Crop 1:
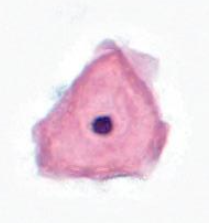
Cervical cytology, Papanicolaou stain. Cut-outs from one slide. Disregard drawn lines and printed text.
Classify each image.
Superficial squamous cell(s).
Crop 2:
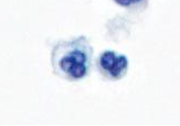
Neutrophil(s).
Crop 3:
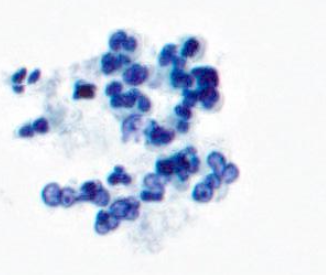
The finding here is neutrophil(s).
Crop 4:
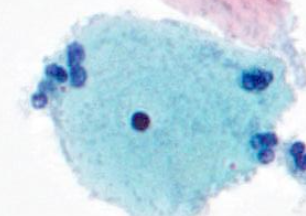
Superficial squamous cell(s). Category: normal cellular component.
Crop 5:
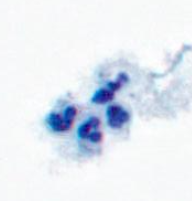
This shows neutrophil(s).